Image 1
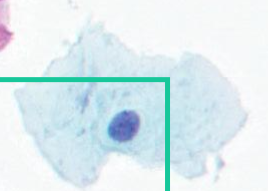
Gynecologic cytology (Pap test).
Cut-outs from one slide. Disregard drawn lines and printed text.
This shows intermediate squamous cell(s).
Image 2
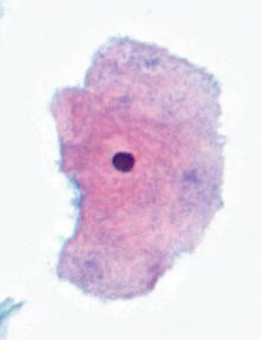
Superficial squamous cell(s). Category: normal cellular component.
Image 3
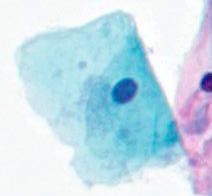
Seen here: intermediate squamous cell(s) (category: normal cellular component).
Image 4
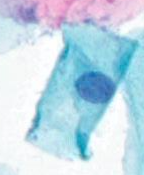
Seen here: intermediate squamous cell(s) (category: normal cellular component).
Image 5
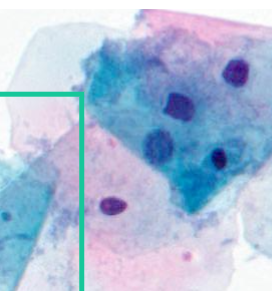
Read as intermediate squamous cell(s).